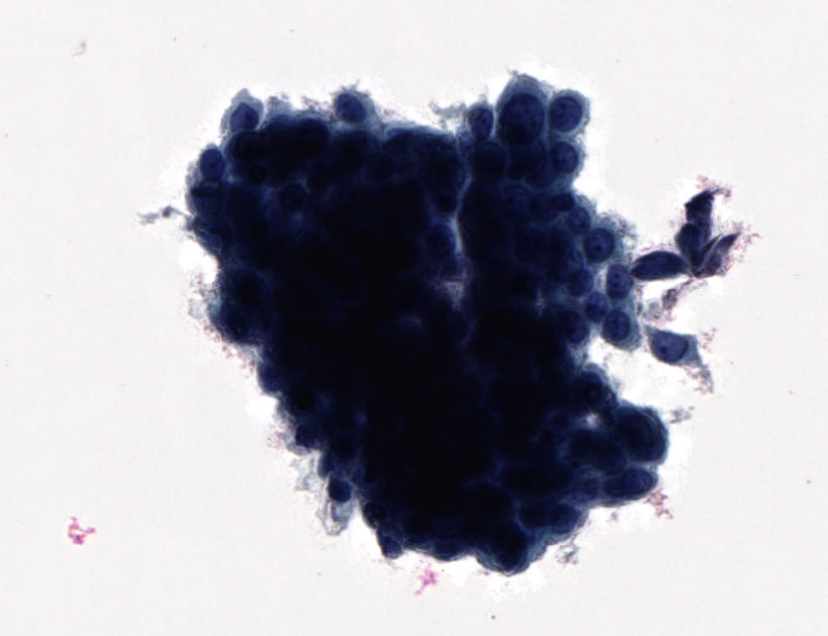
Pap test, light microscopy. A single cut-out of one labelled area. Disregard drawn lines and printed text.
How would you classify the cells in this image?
Interpretation: ASC-H.